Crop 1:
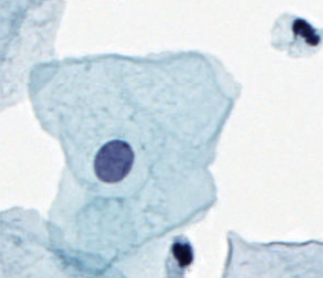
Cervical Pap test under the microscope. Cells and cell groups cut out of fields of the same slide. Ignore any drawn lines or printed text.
The finding here is intermediate squamous cell(s).
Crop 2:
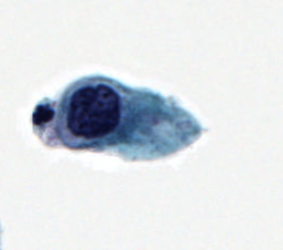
The finding here is HSIL.
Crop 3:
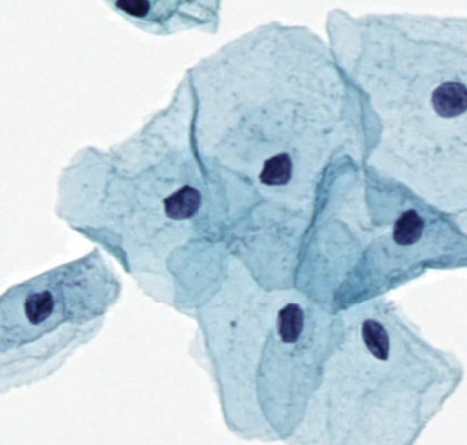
The finding here is intermediate squamous cell(s).
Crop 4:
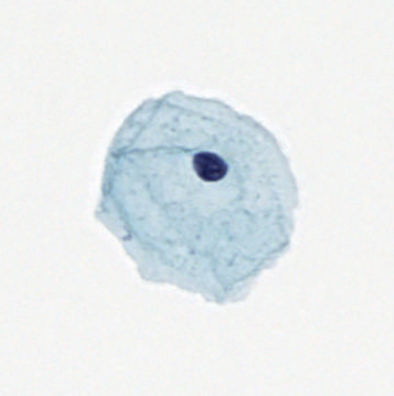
The finding here is intermediate squamous cell(s).